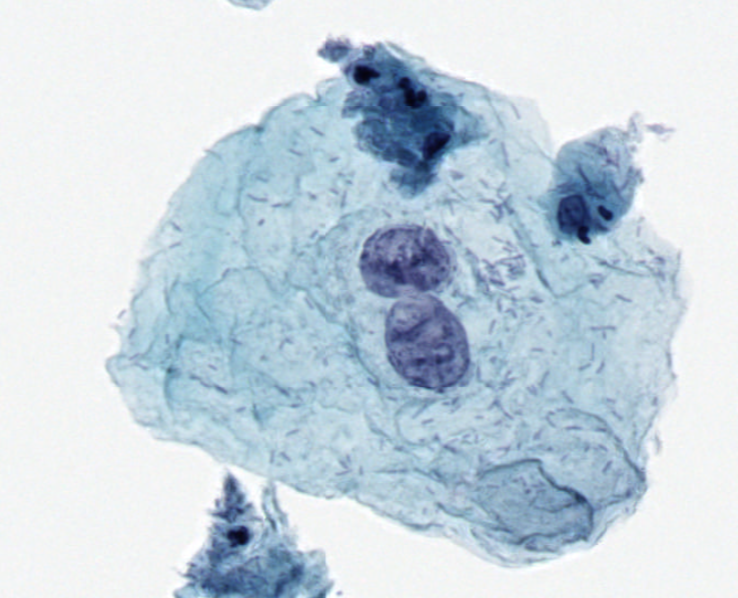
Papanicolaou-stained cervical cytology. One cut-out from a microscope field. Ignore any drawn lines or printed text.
Finding: squamous cell(s) with repair
Category: non-neoplastic finding